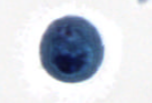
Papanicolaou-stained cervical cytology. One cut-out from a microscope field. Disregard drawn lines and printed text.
Finding: parabasal cell(s)
Category: normal cellular component